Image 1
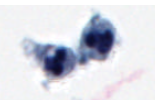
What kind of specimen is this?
Gynecologic cytology (Pap test).
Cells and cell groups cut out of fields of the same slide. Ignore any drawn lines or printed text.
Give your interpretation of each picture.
This shows neutrophil(s).
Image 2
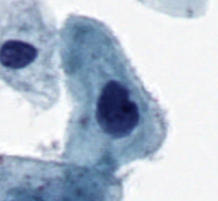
Atypical squamous cells of undetermined significance (ASC-US). Category: epithelial cell abnormality, squamous.